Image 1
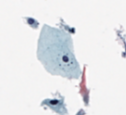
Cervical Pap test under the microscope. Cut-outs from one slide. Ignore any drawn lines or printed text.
Read as superficial squamous cell(s).
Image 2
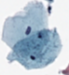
Interpretation: superficial squamous cell(s).
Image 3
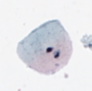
Superficial squamous cell(s).
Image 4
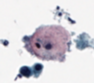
Interpretation: superficial squamous cell(s).